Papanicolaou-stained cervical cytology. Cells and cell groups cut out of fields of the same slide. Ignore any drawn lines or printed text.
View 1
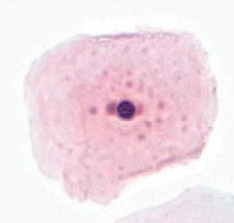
Finding: superficial squamous cell(s)
Category: normal cellular component
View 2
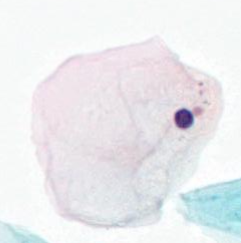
Finding: superficial squamous cell(s)
Category: normal cellular component
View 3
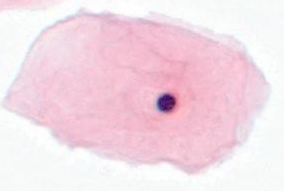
Finding: superficial squamous cell(s)
Category: normal cellular component
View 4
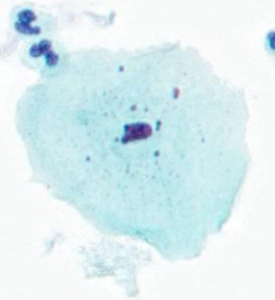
Finding: superficial squamous cell(s)
Category: normal cellular component
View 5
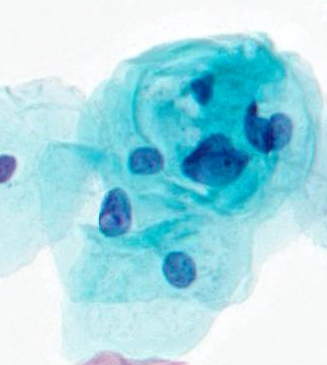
Finding: low-grade squamous intraepithelial lesion (LSIL)
Category: epithelial cell abnormality, squamous
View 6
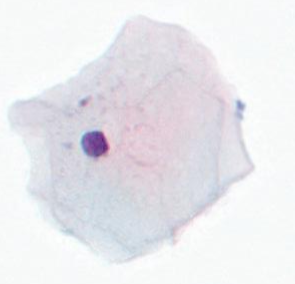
Finding: superficial squamous cell(s)
Category: normal cellular component
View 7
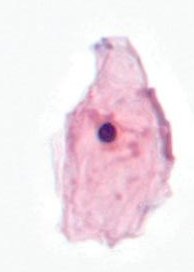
Finding: superficial squamous cell(s)
Category: normal cellular component
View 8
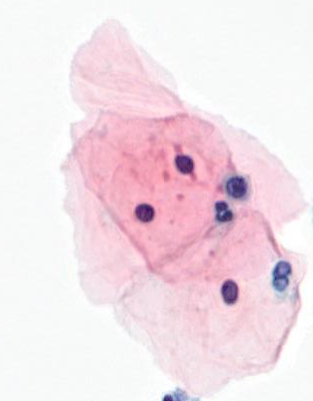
Finding: superficial squamous cell(s)
Category: normal cellular component